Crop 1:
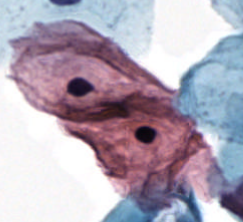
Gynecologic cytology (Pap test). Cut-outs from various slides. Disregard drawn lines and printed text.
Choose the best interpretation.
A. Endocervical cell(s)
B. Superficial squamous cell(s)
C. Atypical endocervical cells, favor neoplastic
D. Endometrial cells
B. Superficial squamous cell(s)
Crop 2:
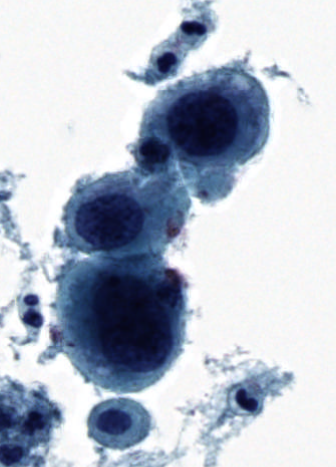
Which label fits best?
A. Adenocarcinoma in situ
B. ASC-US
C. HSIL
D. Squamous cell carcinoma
C. HSIL
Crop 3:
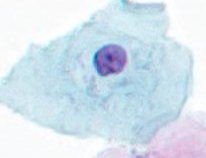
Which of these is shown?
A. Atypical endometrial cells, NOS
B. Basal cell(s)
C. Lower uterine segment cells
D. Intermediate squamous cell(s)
D. Intermediate squamous cell(s)